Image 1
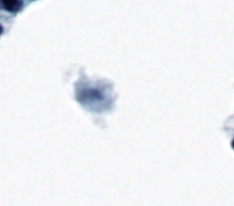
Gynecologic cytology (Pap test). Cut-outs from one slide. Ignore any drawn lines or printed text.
{"finding": "Trichomonas vaginalis", "category": "organism"}
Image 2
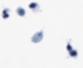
{"finding": "Trichomonas vaginalis", "category": "organism"}
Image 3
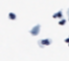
{"finding": "Trichomonas vaginalis", "category": "organism"}